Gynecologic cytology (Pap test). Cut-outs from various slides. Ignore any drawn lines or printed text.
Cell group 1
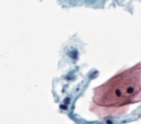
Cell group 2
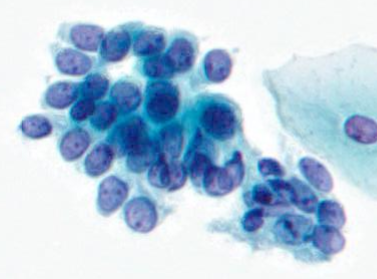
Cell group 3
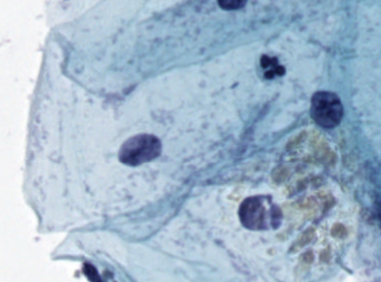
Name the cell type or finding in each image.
Cell group 1: Trichomonas vaginalis
Cell group 2: endocervical cell(s)
Cell group 3: intermediate squamous cell(s)